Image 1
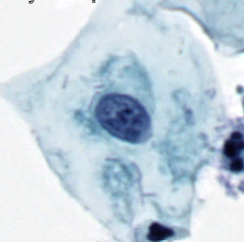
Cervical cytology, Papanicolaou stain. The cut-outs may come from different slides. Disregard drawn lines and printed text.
{"finding": "intermediate squamous cell(s)", "category": "normal cellular component"}
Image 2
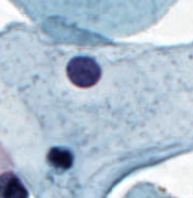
{"finding": "intermediate squamous cell(s)", "category": "normal cellular component"}
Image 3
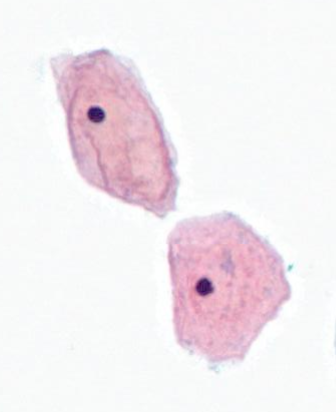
{"finding": "superficial squamous cell(s)", "category": "normal cellular component"}
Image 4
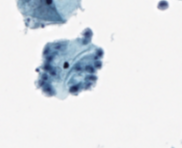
{"finding": "Trichomonas vaginalis", "category": "organism"}
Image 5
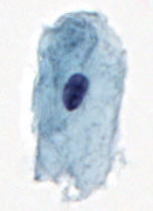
{"finding": "intermediate squamous cell(s)", "category": "normal cellular component"}
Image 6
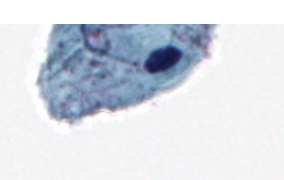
{"finding": "intermediate squamous cell(s)", "category": "normal cellular component"}